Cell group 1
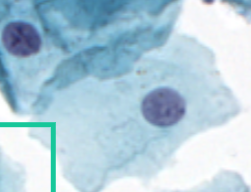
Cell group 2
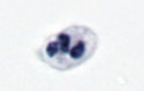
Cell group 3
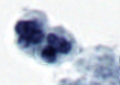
Gynecologic cytology (Pap test).
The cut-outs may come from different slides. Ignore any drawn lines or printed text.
Cell group 1: intermediate squamous cell(s)
Cell group 2: neutrophil(s)
Cell group 3: neutrophil(s)